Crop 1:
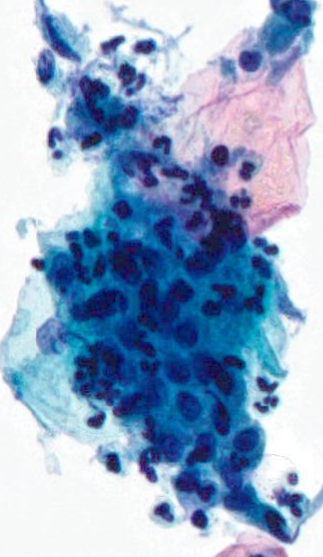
Gynecologic cytology (Pap test).
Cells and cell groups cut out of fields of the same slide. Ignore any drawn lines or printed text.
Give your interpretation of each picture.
Squamous metaplasia.
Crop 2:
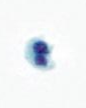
Read as neutrophil(s).
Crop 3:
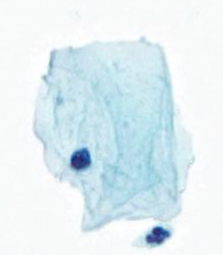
Seen here: superficial squamous cell(s) (category: normal cellular component).